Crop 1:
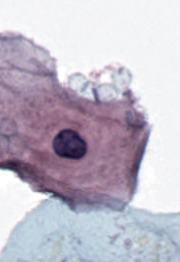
Pap test, light microscopy.
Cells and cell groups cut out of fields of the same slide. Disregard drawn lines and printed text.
Superficial squamous cell(s). Category: normal cellular component.
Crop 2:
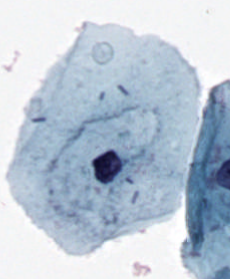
Intermediate squamous cell(s).
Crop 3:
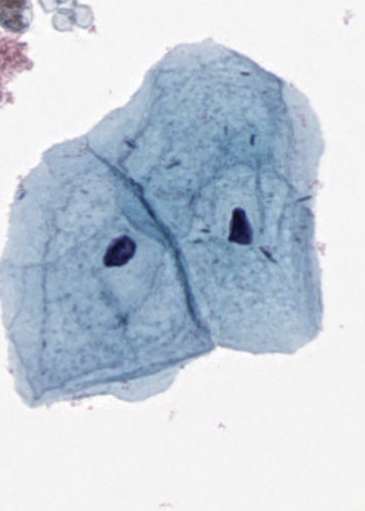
Read as intermediate squamous cell(s).